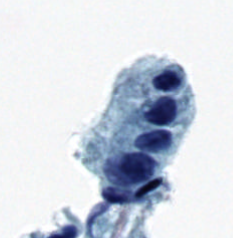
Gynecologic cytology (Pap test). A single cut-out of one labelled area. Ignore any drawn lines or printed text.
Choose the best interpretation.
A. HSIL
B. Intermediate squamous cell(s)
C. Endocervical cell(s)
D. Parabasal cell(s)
C. Endocervical cell(s)